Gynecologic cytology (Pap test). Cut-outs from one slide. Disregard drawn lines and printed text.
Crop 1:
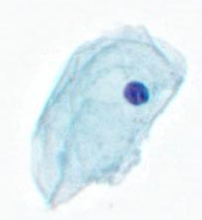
Read as intermediate squamous cell(s).
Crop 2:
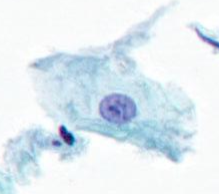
This shows intermediate squamous cell(s).
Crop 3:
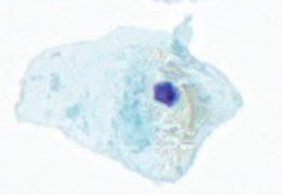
Intermediate squamous cell(s). Category: normal cellular component.
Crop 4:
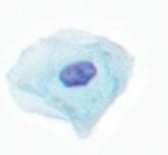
Seen here: intermediate squamous cell(s) (category: normal cellular component).
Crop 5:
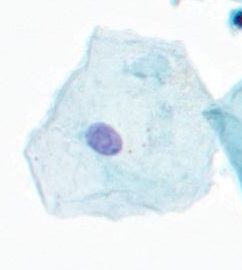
Intermediate squamous cell(s).